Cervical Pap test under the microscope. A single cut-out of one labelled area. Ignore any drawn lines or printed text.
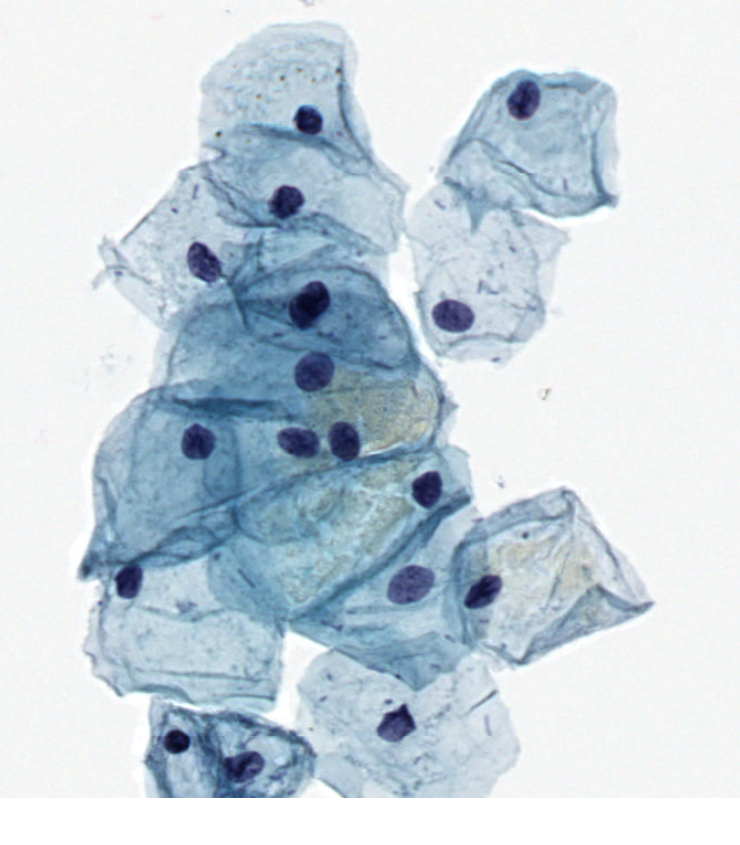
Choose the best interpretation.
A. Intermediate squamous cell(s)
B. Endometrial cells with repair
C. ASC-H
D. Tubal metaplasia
A. Intermediate squamous cell(s)